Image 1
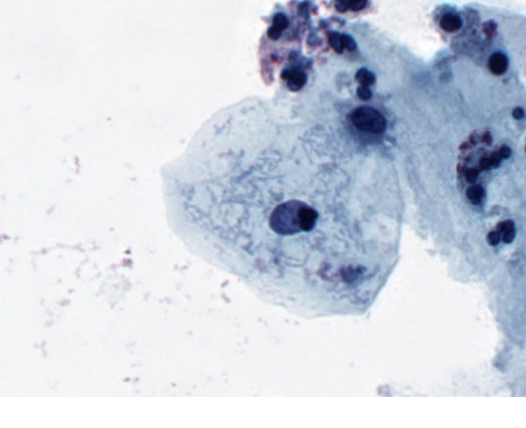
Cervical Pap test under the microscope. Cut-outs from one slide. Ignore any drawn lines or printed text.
This shows intermediate squamous cell(s).
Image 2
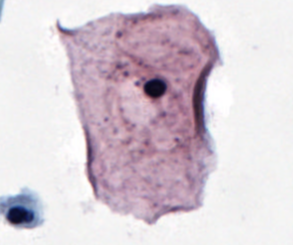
Read as superficial squamous cell(s).
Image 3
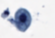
Read as squamous metaplasia.
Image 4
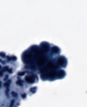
Interpretation: atypical endocervical cells, favor neoplastic.
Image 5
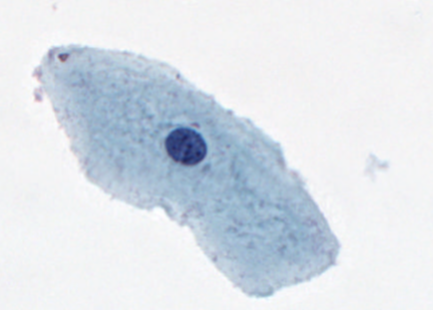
Interpretation: intermediate squamous cell(s).
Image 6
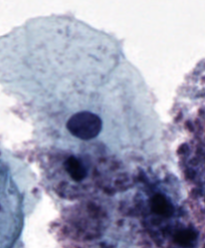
The finding here is intermediate squamous cell(s).
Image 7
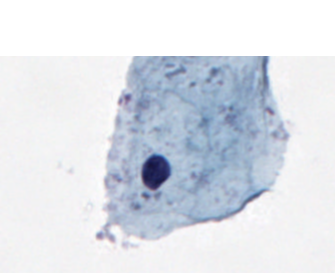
The finding here is intermediate squamous cell(s).
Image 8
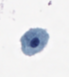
Squamous metaplasia.